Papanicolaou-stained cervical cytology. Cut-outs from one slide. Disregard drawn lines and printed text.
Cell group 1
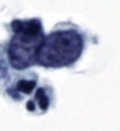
Seen here: high-grade squamous intraepithelial lesion (HSIL) (category: epithelial cell abnormality, squamous).
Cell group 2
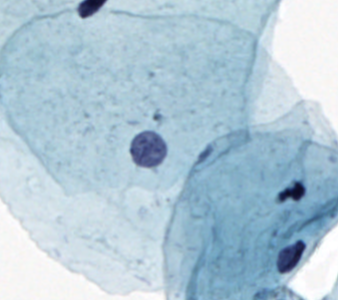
This shows intermediate squamous cell(s).
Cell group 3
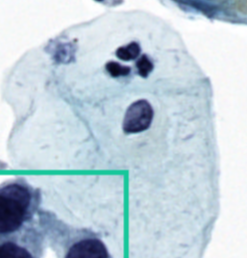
The finding here is intermediate squamous cell(s).